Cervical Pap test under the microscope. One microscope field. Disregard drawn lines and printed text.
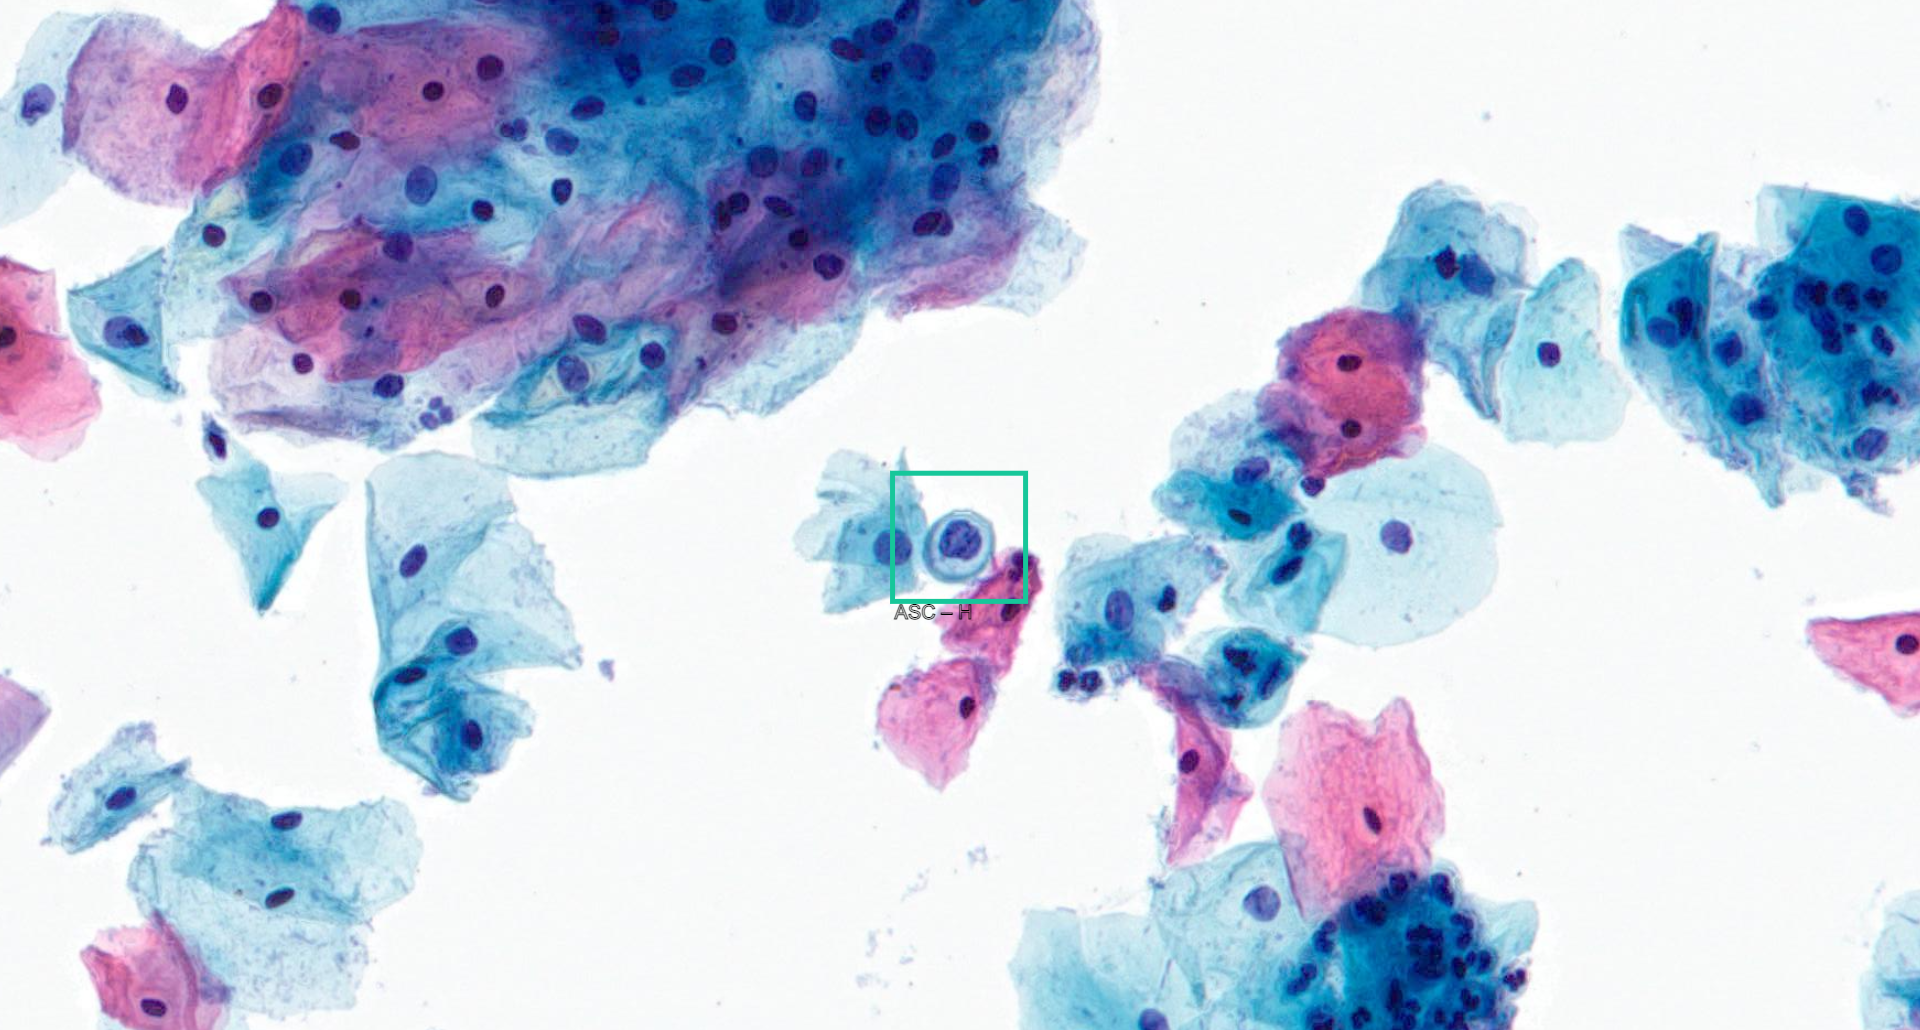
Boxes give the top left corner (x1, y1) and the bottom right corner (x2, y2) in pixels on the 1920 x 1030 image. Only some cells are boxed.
Superficial squamous cell(s) at x1=161, y1=811, x2=388, y2=1002
Superficial squamous cell(s) at x1=172, y1=449, x2=341, y2=611
Superficial squamous cell(s) at x1=871, y1=663, x2=1013, y2=785
Superficial squamous cell(s) at x1=1227, y1=259, x2=1469, y2=512
Superficial squamous cell(s) at x1=1238, y1=688, x2=1516, y2=943
Superficial squamous cell(s) at x1=1267, y1=308, x2=1431, y2=499
Superficial squamous cell(s) at x1=1472, y1=279, x2=1645, y2=459